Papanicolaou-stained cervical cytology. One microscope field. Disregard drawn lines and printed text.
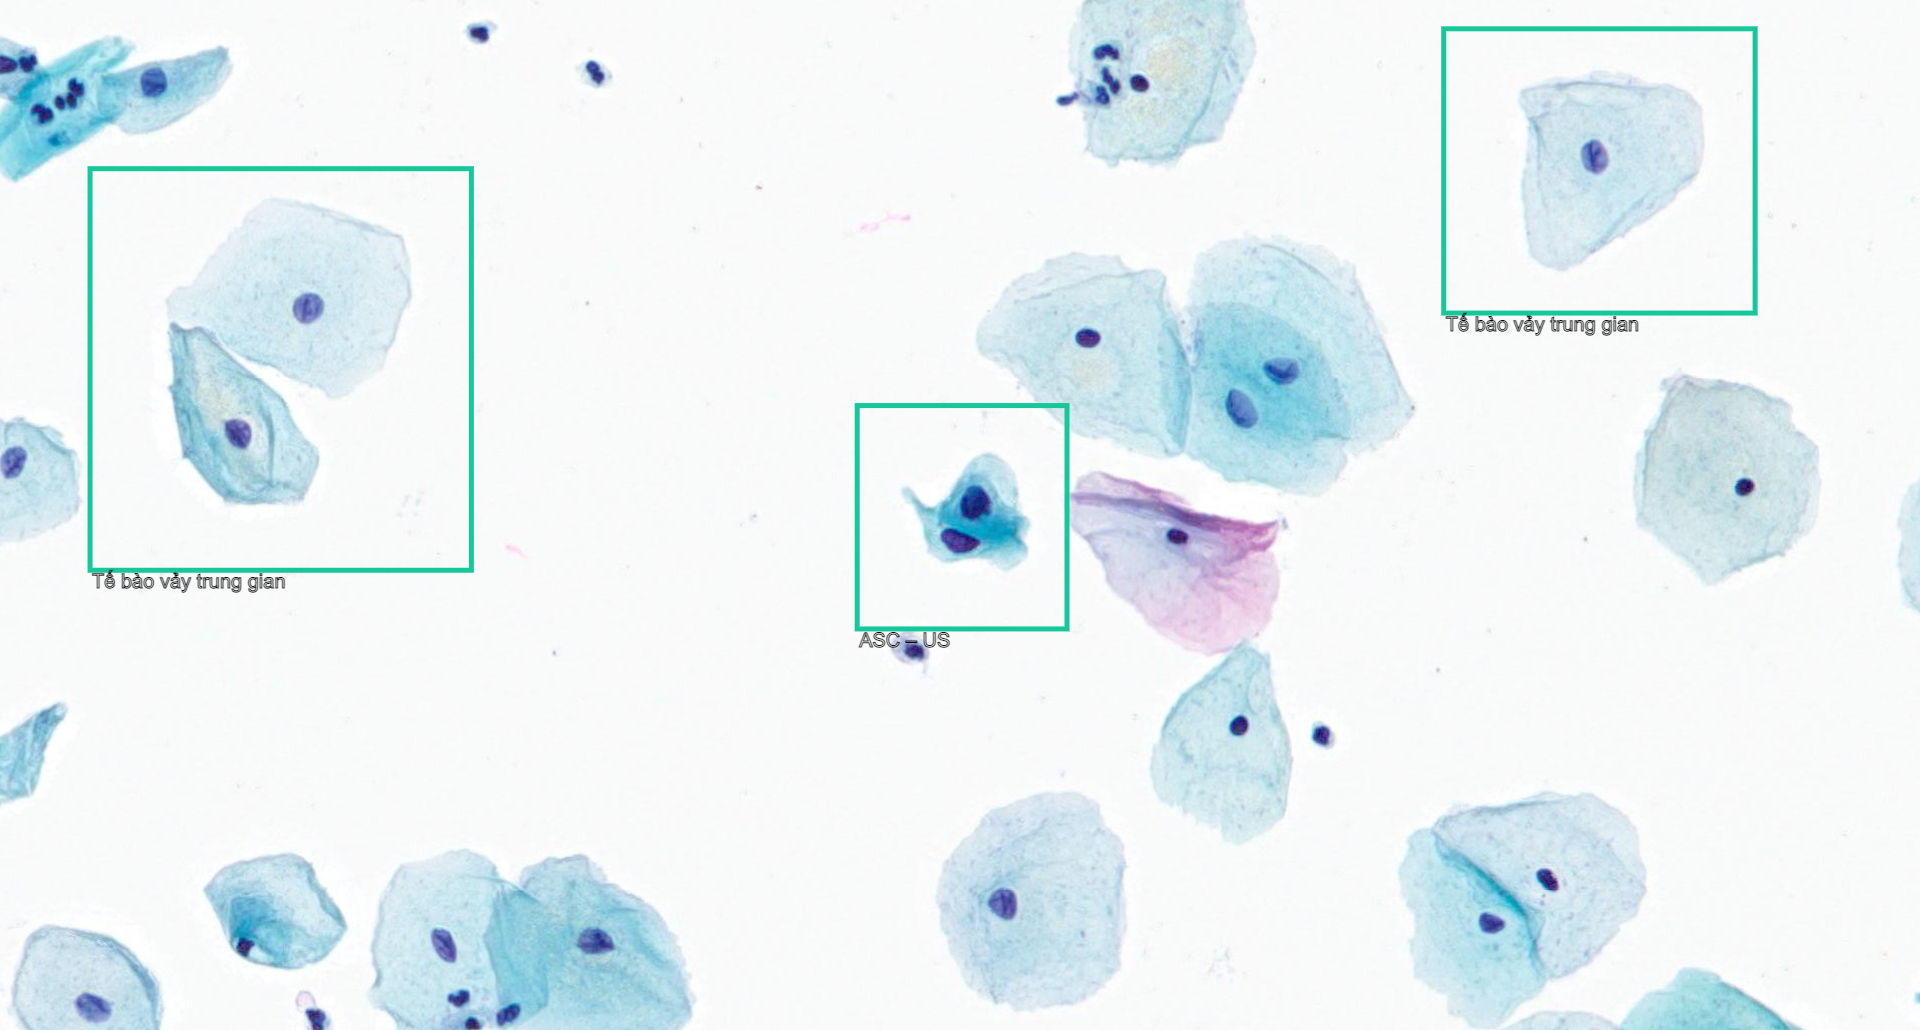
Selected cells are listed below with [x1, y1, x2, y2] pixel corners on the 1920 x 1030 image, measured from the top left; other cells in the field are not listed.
- [117, 175, 471, 552]: intermediate squamous cell(s)
- [853, 394, 1065, 615]: ASC-US
- [882, 767, 1166, 1030]: intermediate squamous cell(s)
- [1123, 624, 1317, 855]: superficial squamous cell(s)
- [1148, 216, 1426, 523]: intermediate squamous cell(s)
- [1464, 36, 1746, 291]: intermediate squamous cell(s)
- [1572, 360, 1868, 611]: superficial squamous cell(s)